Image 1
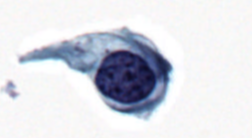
Pap test, light microscopy.
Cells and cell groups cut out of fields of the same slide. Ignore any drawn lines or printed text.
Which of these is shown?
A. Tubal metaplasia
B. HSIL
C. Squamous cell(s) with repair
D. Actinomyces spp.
B. HSIL
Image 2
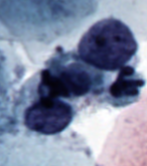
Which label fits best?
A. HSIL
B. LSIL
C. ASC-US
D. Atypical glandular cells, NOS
A. HSIL
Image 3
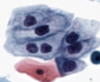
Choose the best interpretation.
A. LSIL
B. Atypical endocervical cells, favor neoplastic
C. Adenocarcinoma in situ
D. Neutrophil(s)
A. LSIL